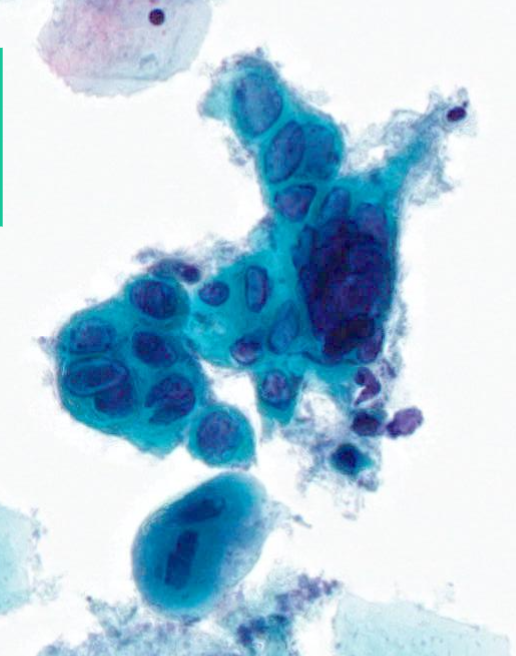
Gynecologic cytology (Pap test).
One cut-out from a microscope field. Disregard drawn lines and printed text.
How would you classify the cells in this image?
Read as cell(s) infected with herpes simplex virus (HSV).